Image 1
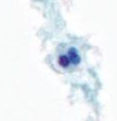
Cervical cytology, Papanicolaou stain.
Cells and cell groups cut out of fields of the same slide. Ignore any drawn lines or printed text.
Interpretation: neutrophil(s).
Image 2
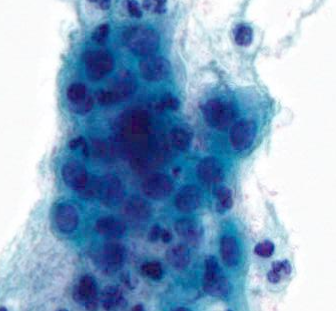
Seen here: squamous metaplasia (category: non-neoplastic finding).
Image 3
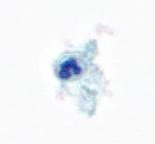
Neutrophil(s).
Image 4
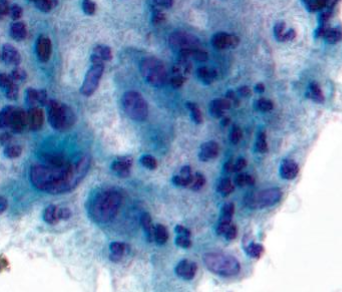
Interpretation: atypical squamous cells, cannot exclude HSIL (ASC-H).